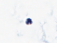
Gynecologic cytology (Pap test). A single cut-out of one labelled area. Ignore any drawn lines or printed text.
Polymorphonuclear neutrophil(s).